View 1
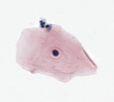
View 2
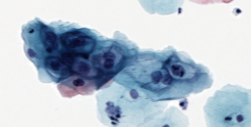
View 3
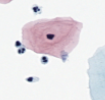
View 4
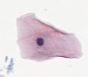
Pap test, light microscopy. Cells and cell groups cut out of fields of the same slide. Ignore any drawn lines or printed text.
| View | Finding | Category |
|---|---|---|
| 1 | superficial squamous cell(s) | normal cellular component |
| 2 | LSIL | epithelial cell abnormality, squamous |
| 3 | superficial squamous cell(s) | normal cellular component |
| 4 | superficial squamous cell(s) | normal cellular component |